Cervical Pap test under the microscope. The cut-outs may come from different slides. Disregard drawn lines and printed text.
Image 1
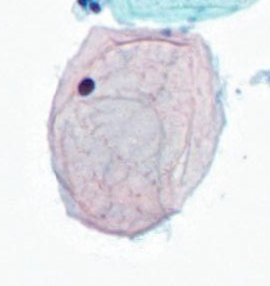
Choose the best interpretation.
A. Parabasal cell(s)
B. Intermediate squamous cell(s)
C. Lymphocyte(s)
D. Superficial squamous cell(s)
D. Superficial squamous cell(s)
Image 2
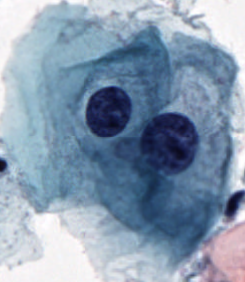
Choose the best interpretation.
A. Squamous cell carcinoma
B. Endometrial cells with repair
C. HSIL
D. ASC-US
D. ASC-US
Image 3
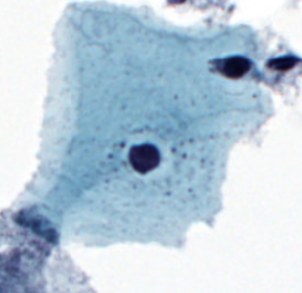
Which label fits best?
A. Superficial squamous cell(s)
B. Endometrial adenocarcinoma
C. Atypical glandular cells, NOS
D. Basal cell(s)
A. Superficial squamous cell(s)